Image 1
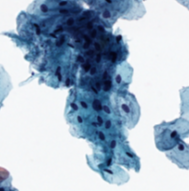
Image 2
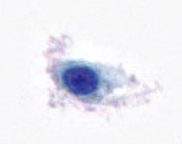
Gynecologic cytology (Pap test).
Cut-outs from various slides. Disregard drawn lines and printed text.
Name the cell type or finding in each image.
Image 1: intermediate squamous cell(s)
Image 2: high-grade squamous intraepithelial lesion (HSIL)